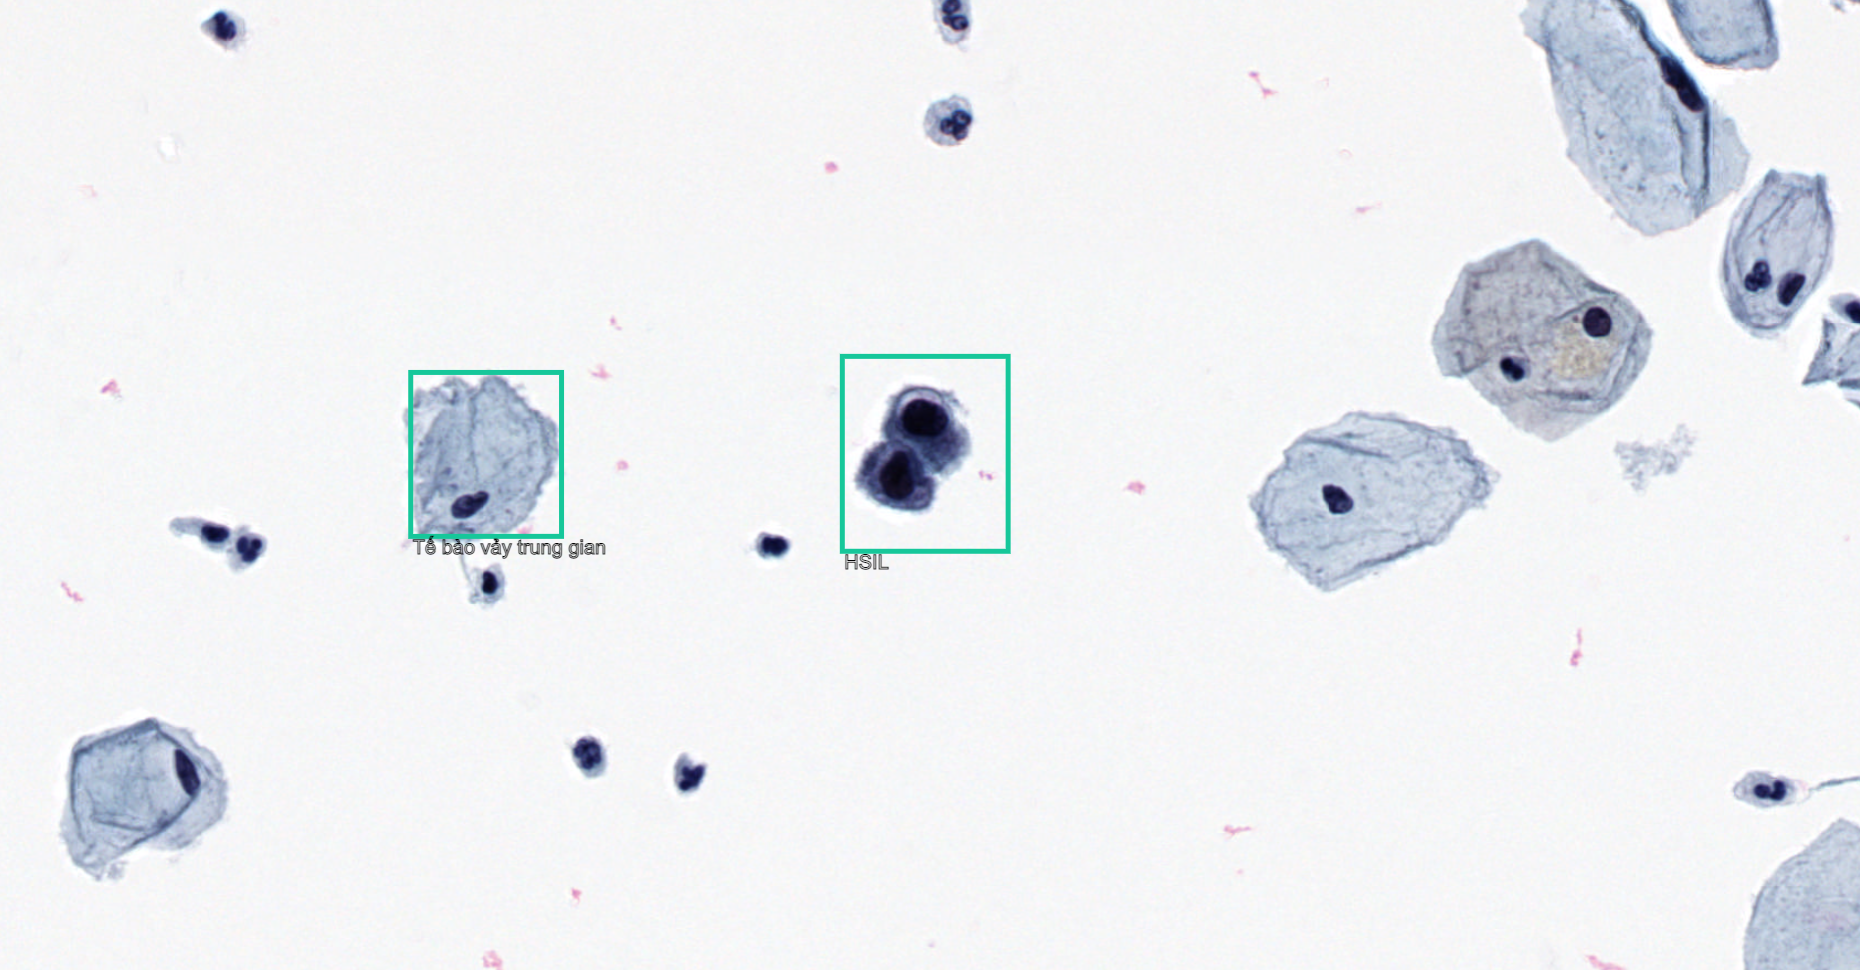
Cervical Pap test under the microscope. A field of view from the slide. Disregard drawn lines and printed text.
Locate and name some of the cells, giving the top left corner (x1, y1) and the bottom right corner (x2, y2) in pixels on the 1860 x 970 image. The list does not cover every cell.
Intermediate squamous cell(s) at x1=57, y1=700, x2=310, y2=849
Intermediate squamous cell(s) at x1=411, y1=372, x2=562, y2=536
High-grade squamous intraepithelial lesion (HSIL) at x1=842, y1=356, x2=1008, y2=551
Intermediate squamous cell(s) at x1=1259, y1=414, x2=1484, y2=584
Superficial squamous cell(s) at x1=1440, y1=257, x2=1652, y2=412
Superficial squamous cell(s) at x1=1554, y1=0, x2=1751, y2=215
Superficial squamous cell(s) at x1=1733, y1=178, x2=1860, y2=333